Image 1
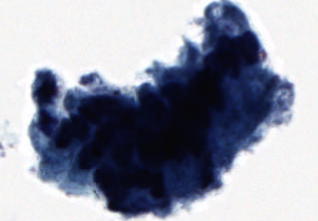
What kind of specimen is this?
Cervical cytology, Papanicolaou stain.
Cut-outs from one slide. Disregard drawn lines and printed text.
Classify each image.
Read as parabasal cell(s).
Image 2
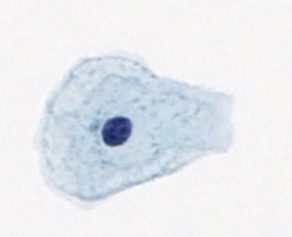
This shows intermediate squamous cell(s).
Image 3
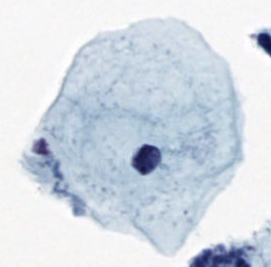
Superficial squamous cell(s).
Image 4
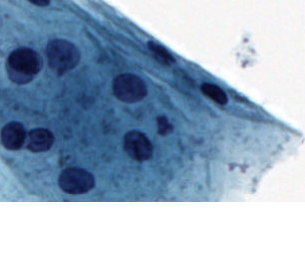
Interpretation: intermediate squamous cell(s).
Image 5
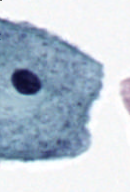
Read as intermediate squamous cell(s).
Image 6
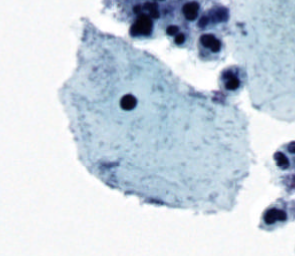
Superficial squamous cell(s).